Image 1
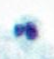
Cervical cytology, Papanicolaou stain.
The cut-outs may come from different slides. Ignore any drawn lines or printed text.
{"finding": "neutrophil(s)"}
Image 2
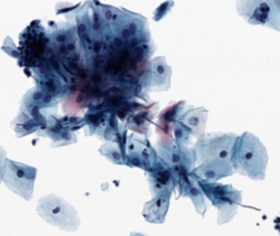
{"finding": "Candida spp.", "category": "organism"}
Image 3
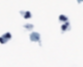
{"finding": "Trichomonas vaginalis", "category": "organism"}
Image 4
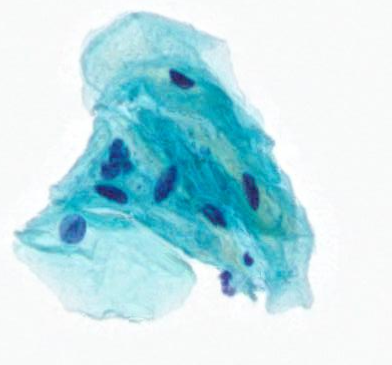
{"finding": "intermediate squamous cell(s)", "category": "normal cellular component"}
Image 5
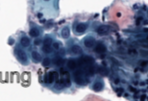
{"finding": "parabasal cell(s)", "category": "normal cellular component"}
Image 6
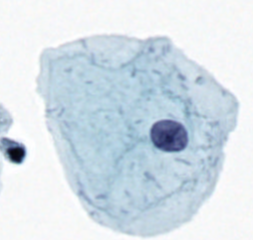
{"finding": "intermediate squamous cell(s)", "category": "normal cellular component"}